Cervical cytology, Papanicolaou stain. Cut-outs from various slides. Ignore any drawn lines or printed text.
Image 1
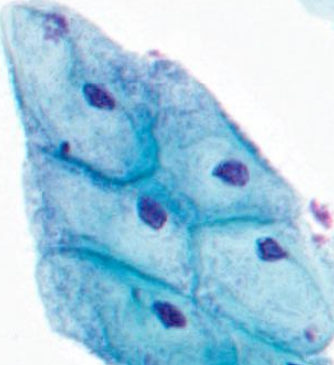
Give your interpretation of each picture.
Gardnerella vaginalis (shift in flora suggestive of bacterial vaginosis). Category: organism.
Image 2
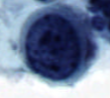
This shows atypical squamous cells, cannot exclude HSIL (ASC-H).
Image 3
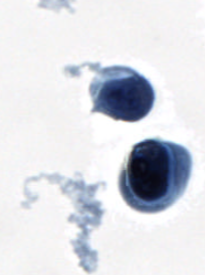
The finding here is atypical squamous cells, cannot exclude HSIL (ASC-H).
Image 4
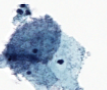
Gardnerella vaginalis (shift in flora suggestive of bacterial vaginosis).
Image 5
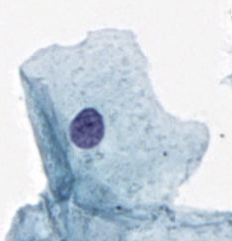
Interpretation: intermediate squamous cell(s).
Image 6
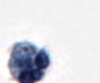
Read as polymorphonuclear neutrophil(s).
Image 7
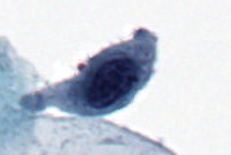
This shows HSIL.
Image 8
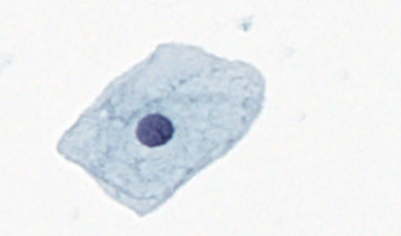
Intermediate squamous cell(s). Category: normal cellular component.